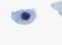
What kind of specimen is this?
Gynecologic cytology (Pap test).
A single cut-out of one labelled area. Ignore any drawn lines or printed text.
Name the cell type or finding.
Interpretation: squamous metaplasia.